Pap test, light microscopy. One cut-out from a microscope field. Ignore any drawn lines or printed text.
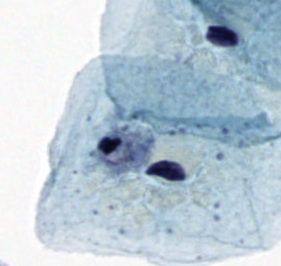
Intermediate squamous cell(s). Category: normal cellular component.